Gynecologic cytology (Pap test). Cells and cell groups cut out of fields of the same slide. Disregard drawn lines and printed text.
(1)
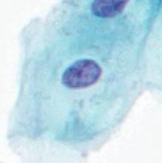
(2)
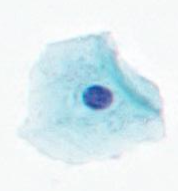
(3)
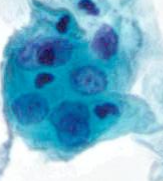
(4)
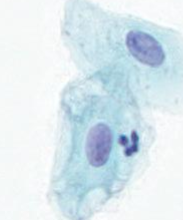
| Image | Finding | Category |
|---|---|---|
| 1 | intermediate squamous cell(s) | normal cellular component |
| 2 | intermediate squamous cell(s) | normal cellular component |
| 3 | squamous metaplasia | non-neoplastic finding |
| 4 | intermediate squamous cell(s) | normal cellular component |